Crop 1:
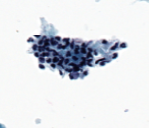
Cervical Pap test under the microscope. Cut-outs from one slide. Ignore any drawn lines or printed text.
This shows neutrophil(s).
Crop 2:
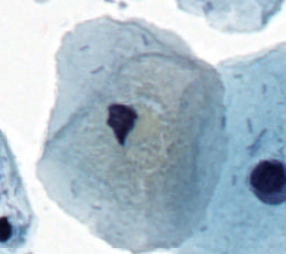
Interpretation: intermediate squamous cell(s).